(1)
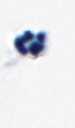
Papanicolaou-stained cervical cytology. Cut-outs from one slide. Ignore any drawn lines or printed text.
Read as neutrophil(s).
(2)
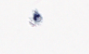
This shows neutrophil(s).